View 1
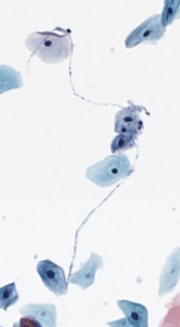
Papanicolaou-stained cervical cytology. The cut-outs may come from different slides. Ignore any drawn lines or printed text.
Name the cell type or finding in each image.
This shows fungal organisms morphologically consistent with Candida spp.
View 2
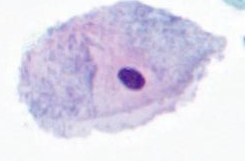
Intermediate squamous cell(s).
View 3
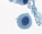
The finding here is parabasal cell(s).
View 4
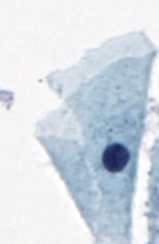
Read as intermediate squamous cell(s).
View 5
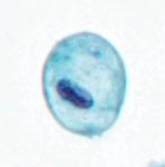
The finding here is squamous metaplasia.